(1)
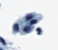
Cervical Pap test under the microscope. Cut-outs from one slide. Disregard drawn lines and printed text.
Finding: endocervical cell(s)
Category: normal cellular component
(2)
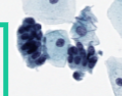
Finding: endocervical cell(s)
Category: normal cellular component